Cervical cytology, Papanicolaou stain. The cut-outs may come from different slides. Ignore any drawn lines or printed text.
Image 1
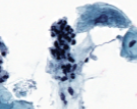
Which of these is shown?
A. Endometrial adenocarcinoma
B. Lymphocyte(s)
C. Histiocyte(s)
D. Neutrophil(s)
D. Neutrophil(s)
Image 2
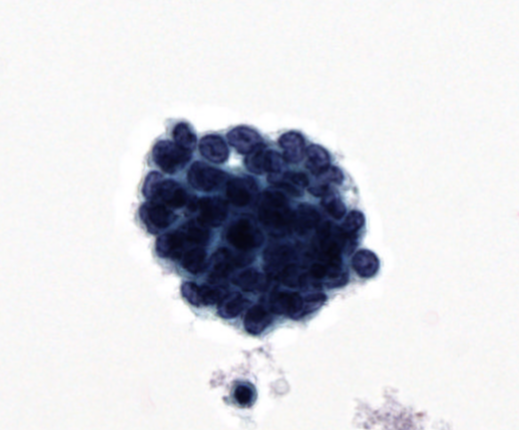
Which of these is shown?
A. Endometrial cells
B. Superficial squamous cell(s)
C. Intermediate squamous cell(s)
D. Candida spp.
A. Endometrial cells
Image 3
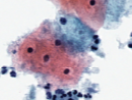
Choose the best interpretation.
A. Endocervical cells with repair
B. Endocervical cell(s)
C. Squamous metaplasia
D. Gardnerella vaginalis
D. Gardnerella vaginalis